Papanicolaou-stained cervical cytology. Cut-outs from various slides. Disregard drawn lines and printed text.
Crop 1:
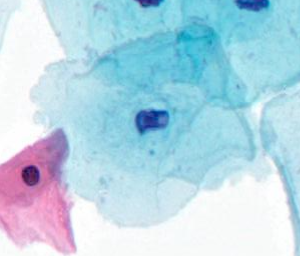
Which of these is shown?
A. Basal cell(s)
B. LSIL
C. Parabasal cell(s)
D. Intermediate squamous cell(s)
D. Intermediate squamous cell(s)
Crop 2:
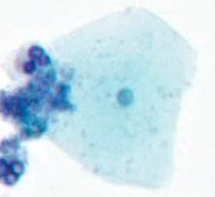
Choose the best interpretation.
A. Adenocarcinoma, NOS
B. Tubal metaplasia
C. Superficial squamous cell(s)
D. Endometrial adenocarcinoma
C. Superficial squamous cell(s)